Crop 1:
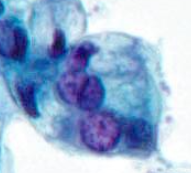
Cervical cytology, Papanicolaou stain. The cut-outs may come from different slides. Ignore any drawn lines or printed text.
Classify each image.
This shows endocervical glandular cell(s).
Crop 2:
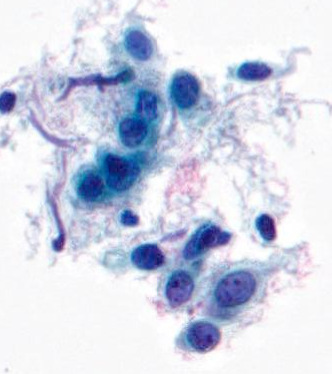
HSIL.
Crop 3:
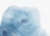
This shows squamous cell(s) with a perinuclear halo.
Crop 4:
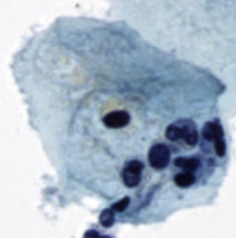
Superficial squamous cell(s).
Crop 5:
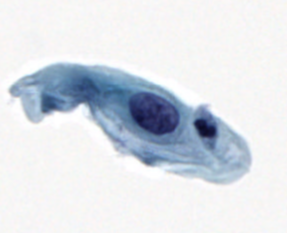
The finding here is LSIL.